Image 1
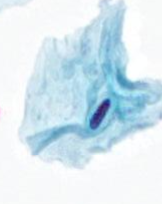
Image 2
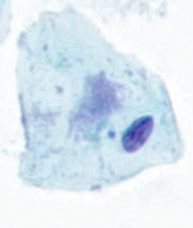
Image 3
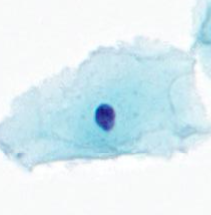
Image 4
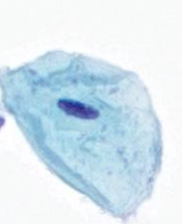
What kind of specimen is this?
Cervical Pap test under the microscope.
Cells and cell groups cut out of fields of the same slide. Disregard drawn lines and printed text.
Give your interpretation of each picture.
Image 1: superficial squamous cell(s)
Image 2: intermediate squamous cell(s)
Image 3: intermediate squamous cell(s)
Image 4: superficial squamous cell(s)